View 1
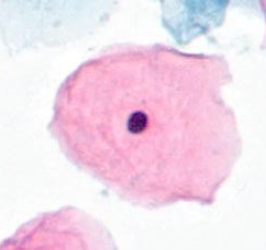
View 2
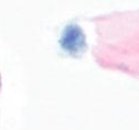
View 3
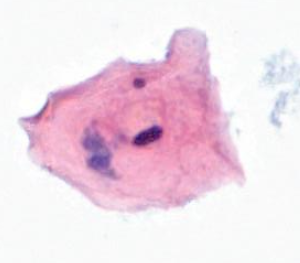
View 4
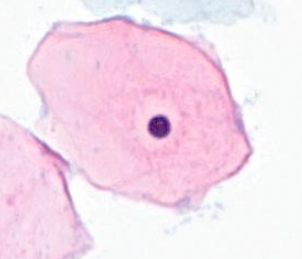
Pap test, light microscopy.
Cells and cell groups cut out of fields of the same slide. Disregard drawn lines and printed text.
View 1: superficial squamous cell(s)
View 2: Trichomonas vaginalis
View 3: superficial squamous cell(s)
View 4: squamous cell(s) with a perinuclear halo